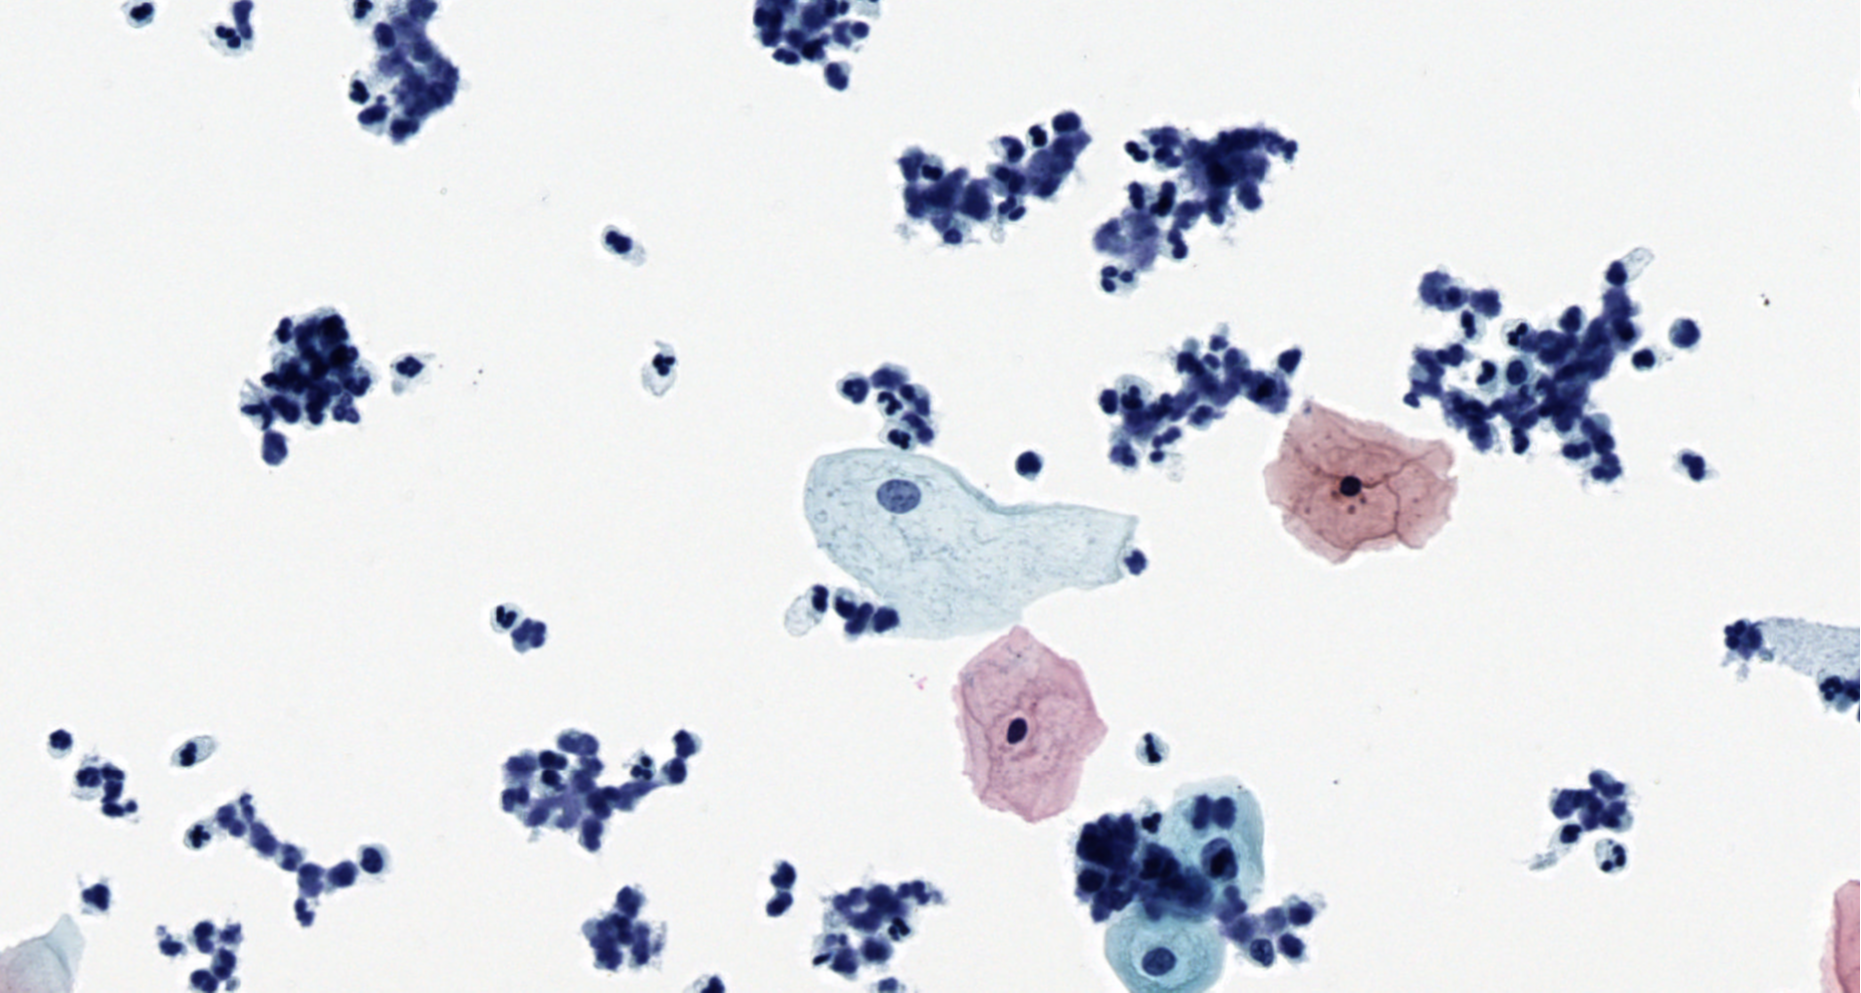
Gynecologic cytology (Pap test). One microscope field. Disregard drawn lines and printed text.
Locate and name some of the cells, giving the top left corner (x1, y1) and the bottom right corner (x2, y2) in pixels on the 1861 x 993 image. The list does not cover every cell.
1. Polymorphonuclear neutrophil(s): x1=188, y1=296, x2=450, y2=489
2. Polymorphonuclear neutrophil(s): x1=474, y1=598, x2=584, y2=673
3. Polymorphonuclear neutrophil(s): x1=522, y1=163, x2=724, y2=436
4. Intermediate squamous cell(s): x1=796, y1=399, x2=1152, y2=644
5. Polymorphonuclear neutrophil(s): x1=885, y1=73, x2=1109, y2=301
6. Superficial squamous cell(s): x1=1251, y1=386, x2=1461, y2=579
7. Polymorphonuclear neutrophil(s): x1=1509, y1=729, x2=1686, y2=922